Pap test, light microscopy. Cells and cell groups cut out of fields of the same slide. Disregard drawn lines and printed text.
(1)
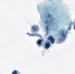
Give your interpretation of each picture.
Trichomonas vaginalis. Category: organism.
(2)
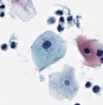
Read as intermediate squamous cell(s).
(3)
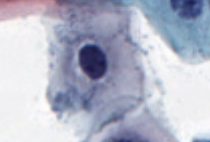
Squamous cell(s) with a perinuclear halo.
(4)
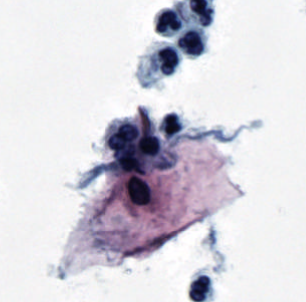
Superficial squamous cell(s). Category: normal cellular component.